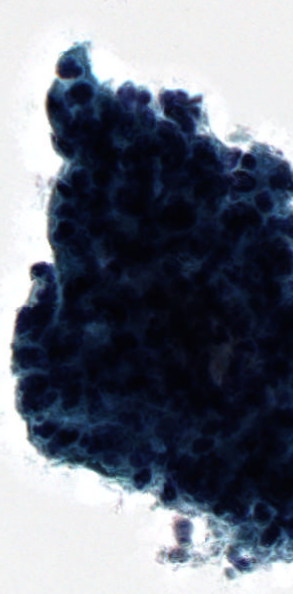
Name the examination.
Pap test, light microscopy.
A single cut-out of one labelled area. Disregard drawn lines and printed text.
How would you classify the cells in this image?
Endocervical cell(s).